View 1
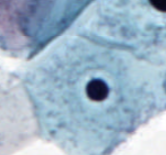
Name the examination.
Cervical cytology, Papanicolaou stain.
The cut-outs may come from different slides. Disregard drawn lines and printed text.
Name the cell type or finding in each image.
Superficial squamous cell(s). Category: normal cellular component.
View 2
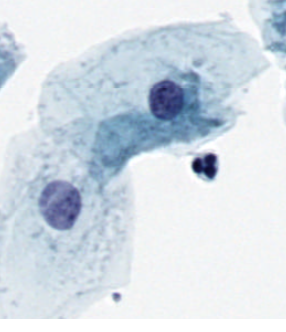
This shows intermediate squamous cell(s).
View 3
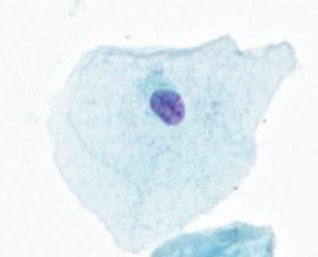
Intermediate squamous cell(s).
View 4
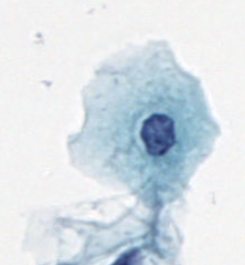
This shows intermediate squamous cell(s).
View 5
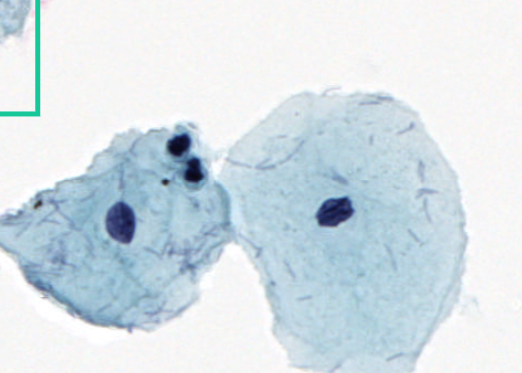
Read as intermediate squamous cell(s).